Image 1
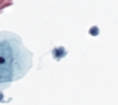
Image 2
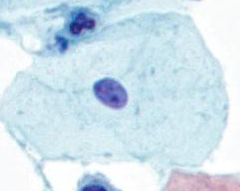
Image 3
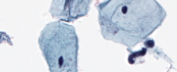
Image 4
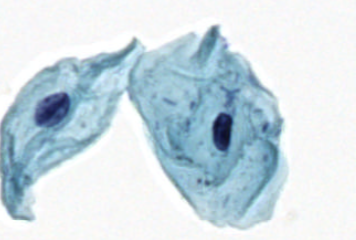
Cervical Pap test under the microscope.
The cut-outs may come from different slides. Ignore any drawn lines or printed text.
{"image_1": "Trichomonas vaginalis", "image_2": "intermediate squamous cell(s)", "image_3": "intermediate squamous cell(s)", "image_4": "intermediate squamous cell(s)"}